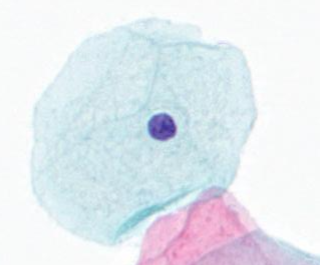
Cervical cytology, Papanicolaou stain.
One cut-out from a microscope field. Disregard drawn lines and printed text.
Interpretation: intermediate squamous cell(s).